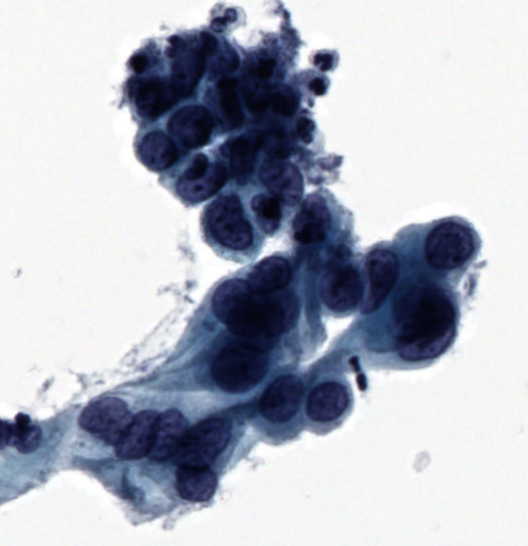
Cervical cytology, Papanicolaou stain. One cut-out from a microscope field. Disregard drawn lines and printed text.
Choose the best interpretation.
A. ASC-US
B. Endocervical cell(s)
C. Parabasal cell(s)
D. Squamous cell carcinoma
B. Endocervical cell(s)